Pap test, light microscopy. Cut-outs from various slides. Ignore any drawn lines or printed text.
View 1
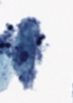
Finding: Gardnerella vaginalis (shift in flora suggestive of bacterial vaginosis)
Category: organism
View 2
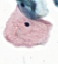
Finding: superficial squamous cell(s)
Category: normal cellular component
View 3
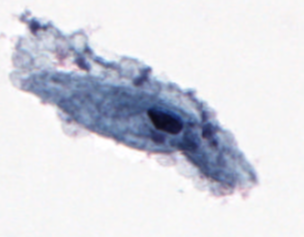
Finding: superficial squamous cell(s)
Category: normal cellular component
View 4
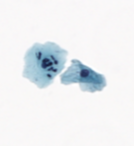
Finding: intermediate squamous cell(s)
Category: normal cellular component
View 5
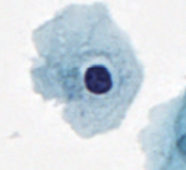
Finding: superficial squamous cell(s)
Category: normal cellular component
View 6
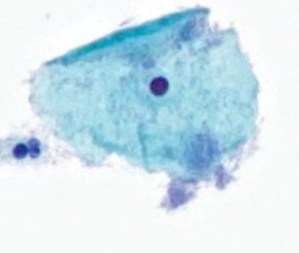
Finding: superficial squamous cell(s)
Category: normal cellular component
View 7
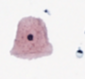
Finding: superficial squamous cell(s)
Category: normal cellular component
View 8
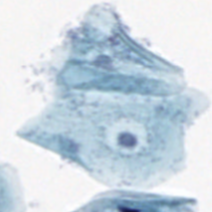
Finding: squamous cell(s) with a perinuclear halo